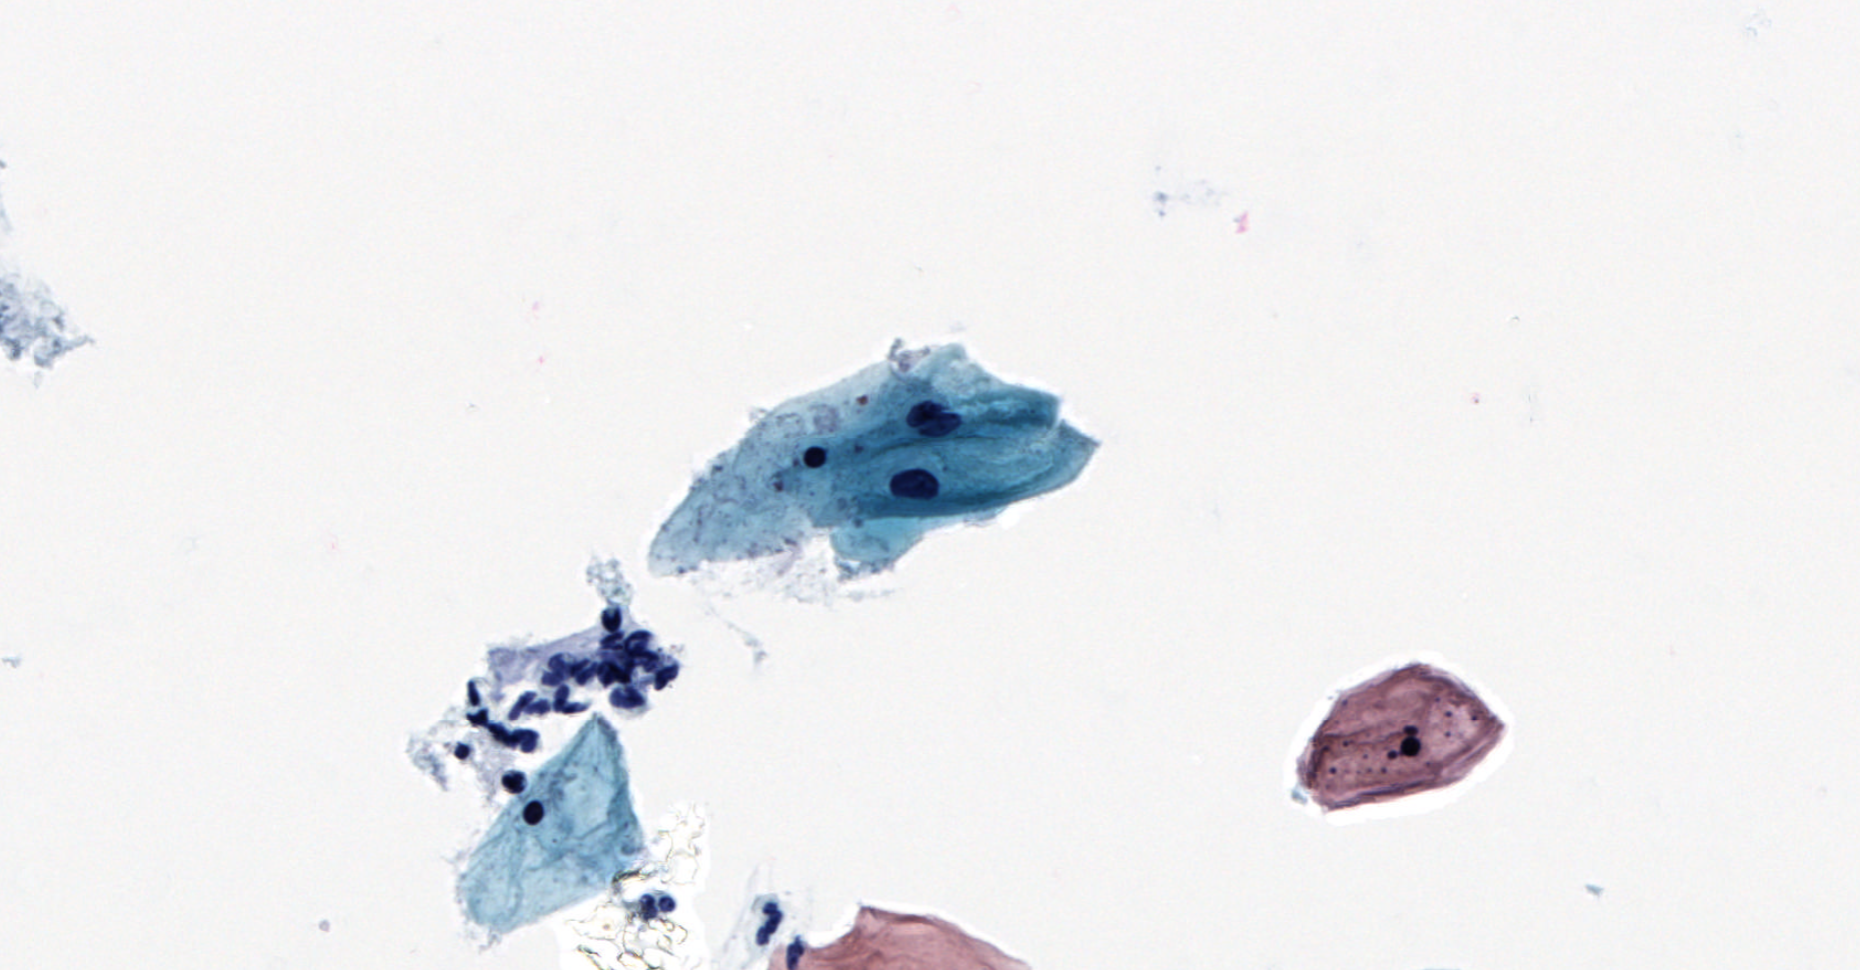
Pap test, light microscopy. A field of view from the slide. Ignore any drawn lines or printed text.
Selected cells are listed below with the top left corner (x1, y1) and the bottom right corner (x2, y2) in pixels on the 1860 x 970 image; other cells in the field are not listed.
1. Neutrophil(s): x1=393, y1=571, x2=712, y2=783
2. Neutrophil(s): x1=570, y1=818, x2=896, y2=970
3. Intermediate squamous cell(s): x1=601, y1=250, x2=1145, y2=587
4. Superficial squamous cell(s): x1=1224, y1=578, x2=1646, y2=936